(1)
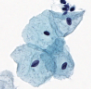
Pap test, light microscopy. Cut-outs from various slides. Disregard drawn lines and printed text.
This shows superficial squamous cell(s).
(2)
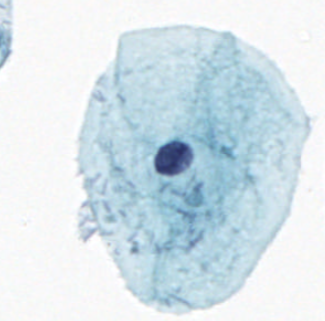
Read as intermediate squamous cell(s).
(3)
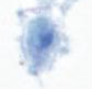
Interpretation: Trichomonas vaginalis.
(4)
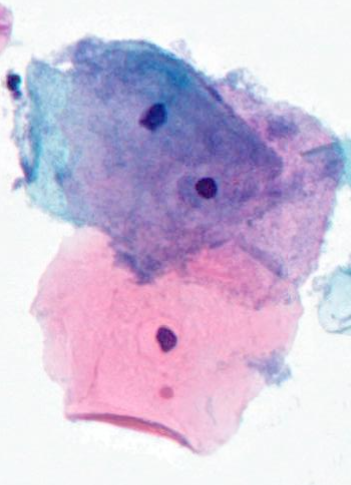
The finding here is superficial squamous cell(s).
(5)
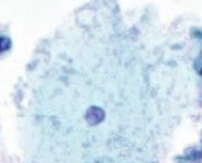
Shift in flora suggestive of bacterial vaginosis. Category: organism.